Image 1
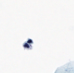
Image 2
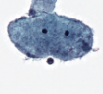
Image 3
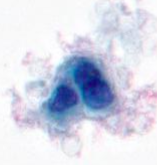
Papanicolaou-stained cervical cytology.
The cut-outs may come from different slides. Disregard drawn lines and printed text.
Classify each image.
Image 1: neutrophil(s)
Image 2: Gardnerella vaginalis
Image 3: high-grade squamous intraepithelial lesion (HSIL)